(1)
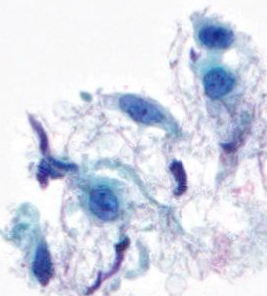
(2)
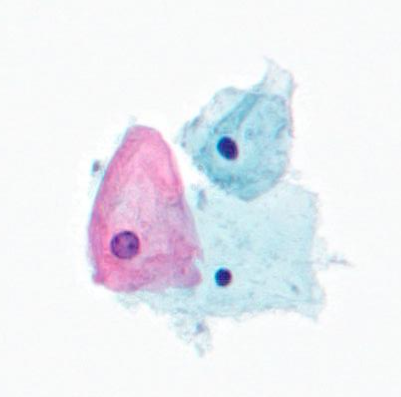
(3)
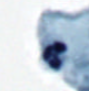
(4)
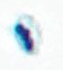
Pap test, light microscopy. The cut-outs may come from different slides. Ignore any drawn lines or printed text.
Image 1: HSIL
Image 2: superficial squamous cell(s)
Image 3: polymorphonuclear neutrophil(s)
Image 4: polymorphonuclear neutrophil(s)